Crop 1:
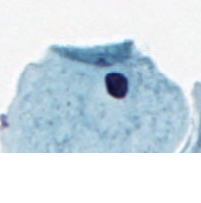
Cervical cytology, Papanicolaou stain.
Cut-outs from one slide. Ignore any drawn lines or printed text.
Superficial squamous cell(s).
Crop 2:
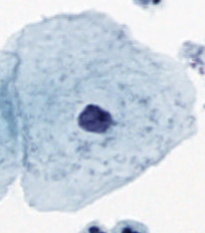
Superficial squamous cell(s).